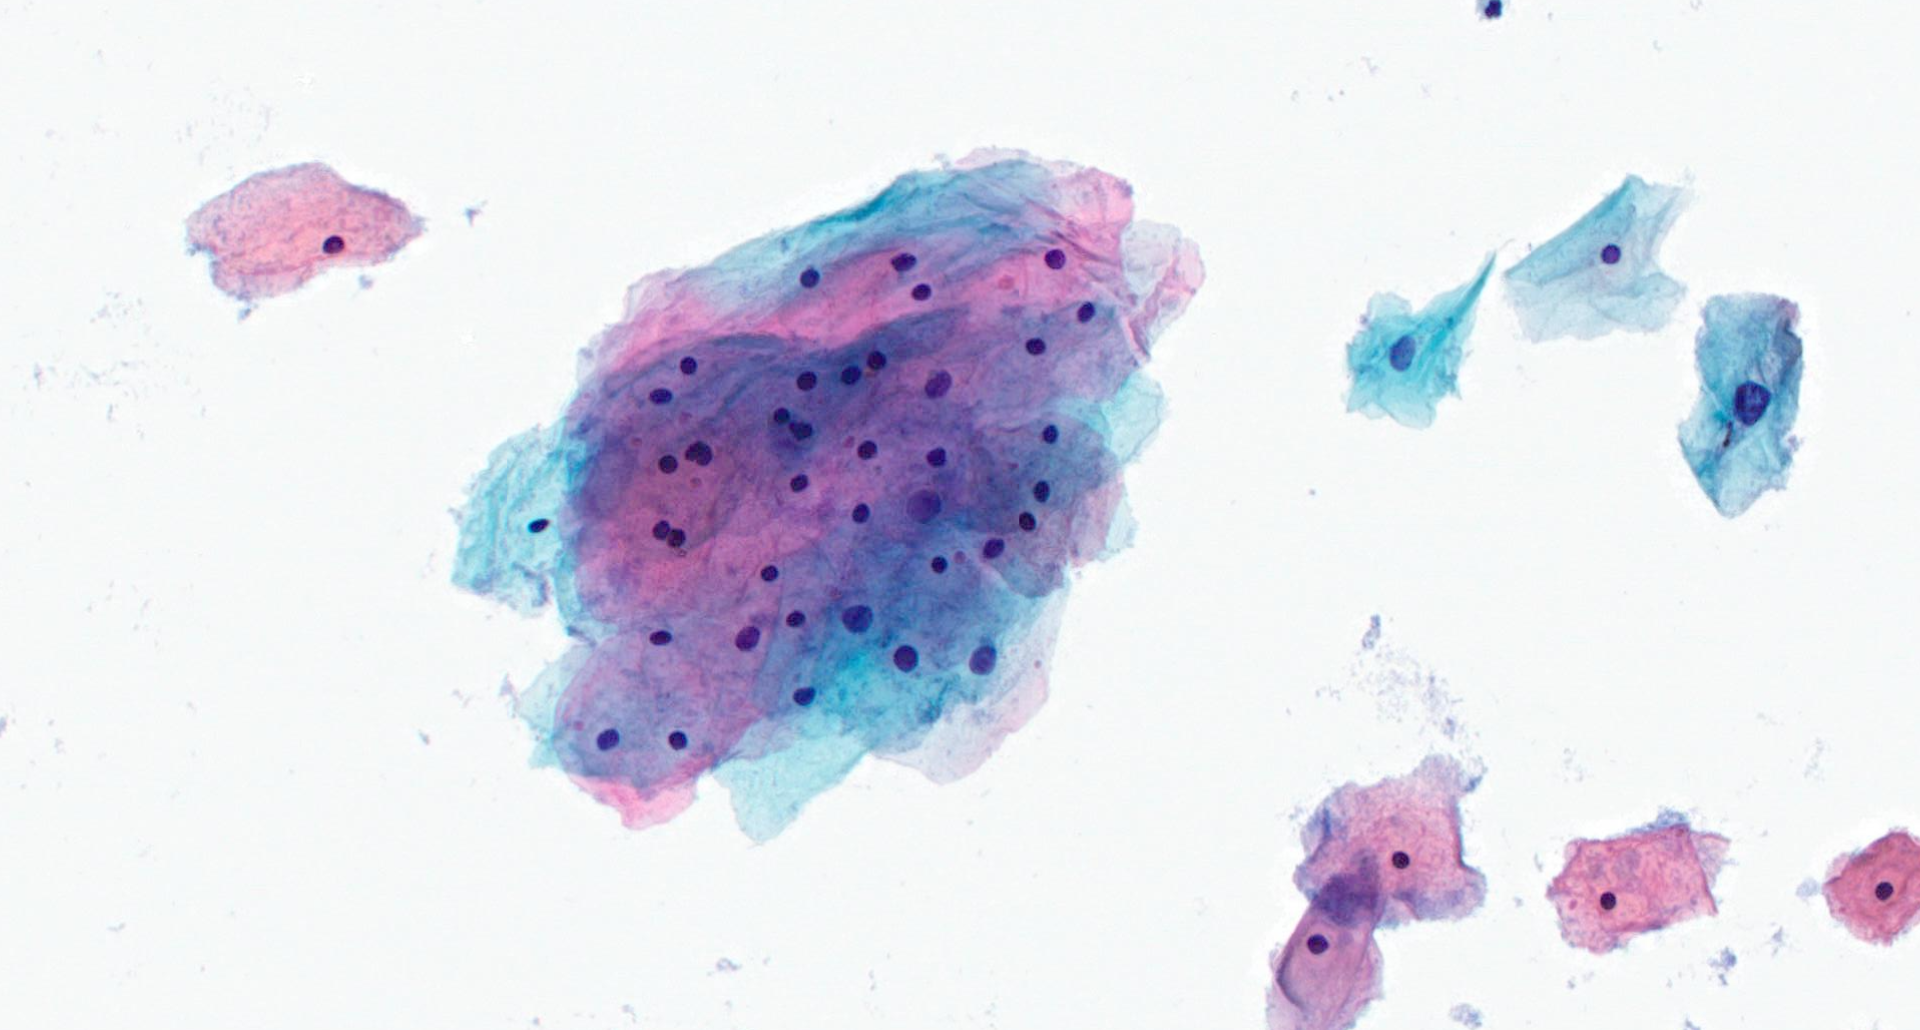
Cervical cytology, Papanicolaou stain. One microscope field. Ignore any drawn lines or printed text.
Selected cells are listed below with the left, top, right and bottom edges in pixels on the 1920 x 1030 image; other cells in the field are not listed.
Superficial squamous cell(s) at left=131, top=126, right=460, bottom=338
Superficial squamous cell(s) at left=1225, top=703, right=1539, bottom=1030
Intermediate squamous cell(s) at left=1322, top=248, right=1493, bottom=428
Superficial squamous cell(s) at left=1489, top=146, right=1694, bottom=351
Superficial squamous cell(s) at left=1548, top=780, right=1753, bottom=967
Atypical squamous cells of undetermined significance (ASC-US) at left=1672, top=293, right=1818, bottom=523